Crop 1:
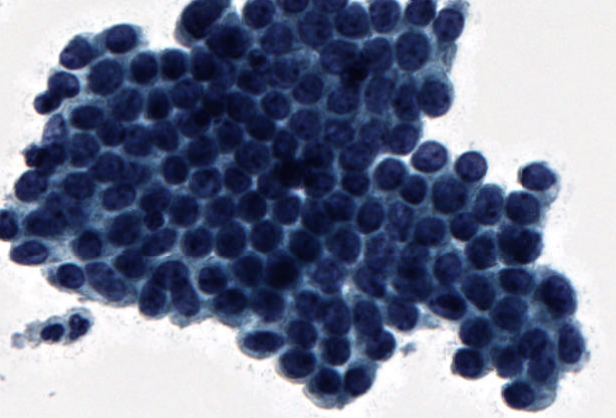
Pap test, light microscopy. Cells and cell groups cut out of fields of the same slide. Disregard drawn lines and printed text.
This shows endocervical glandular cell(s).
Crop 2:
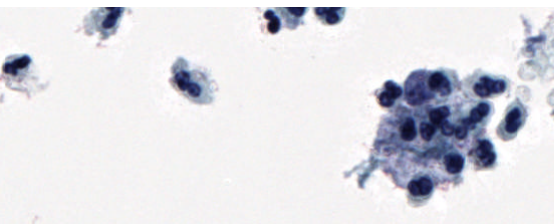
The finding here is neutrophil(s).